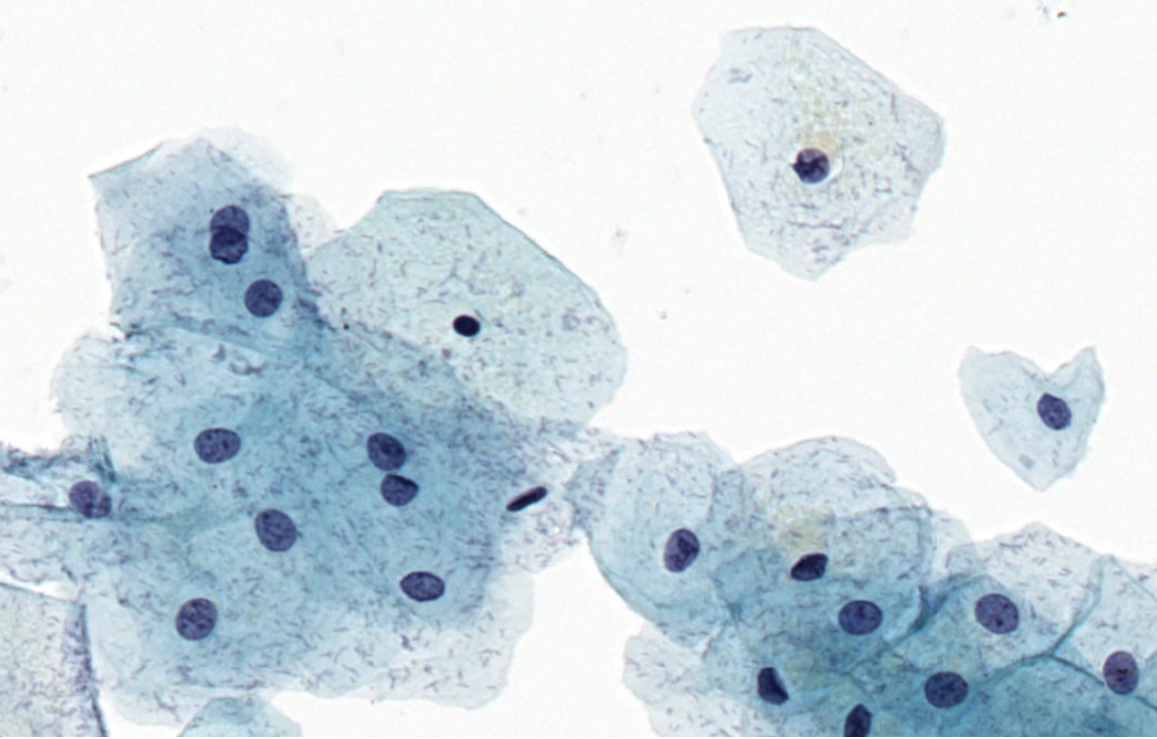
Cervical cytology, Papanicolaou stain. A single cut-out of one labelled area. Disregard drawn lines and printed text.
Finding: intermediate squamous cell(s)
Category: normal cellular component